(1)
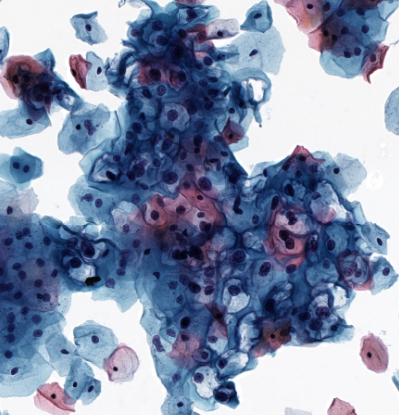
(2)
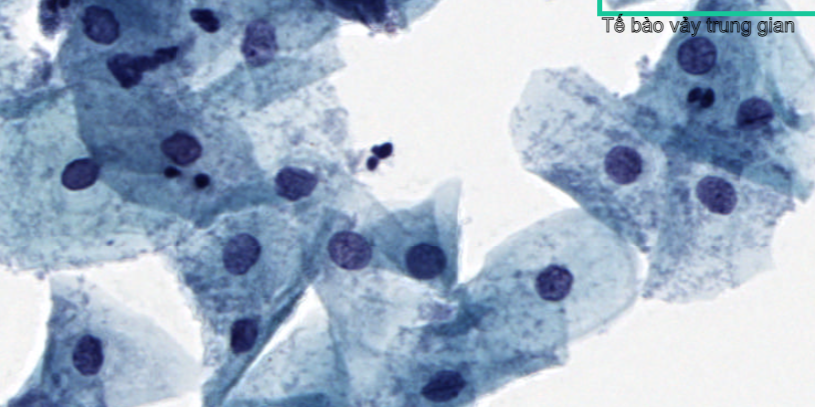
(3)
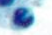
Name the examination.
Papanicolaou-stained cervical cytology.
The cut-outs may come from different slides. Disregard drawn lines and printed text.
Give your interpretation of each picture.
Image 1: low-grade squamous intraepithelial lesion (LSIL)
Image 2: intermediate squamous cell(s)
Image 3: polymorphonuclear neutrophil(s)